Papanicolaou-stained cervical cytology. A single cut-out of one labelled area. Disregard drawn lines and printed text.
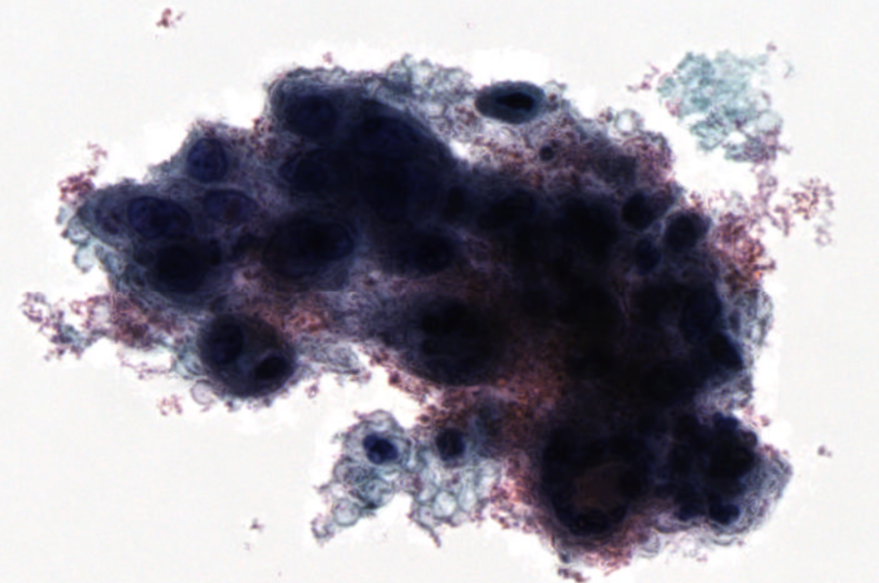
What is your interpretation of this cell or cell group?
Interpretation: squamous cell carcinoma (SCC).